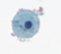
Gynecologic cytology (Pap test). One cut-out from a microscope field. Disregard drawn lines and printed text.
Interpretation: parabasal cell(s).